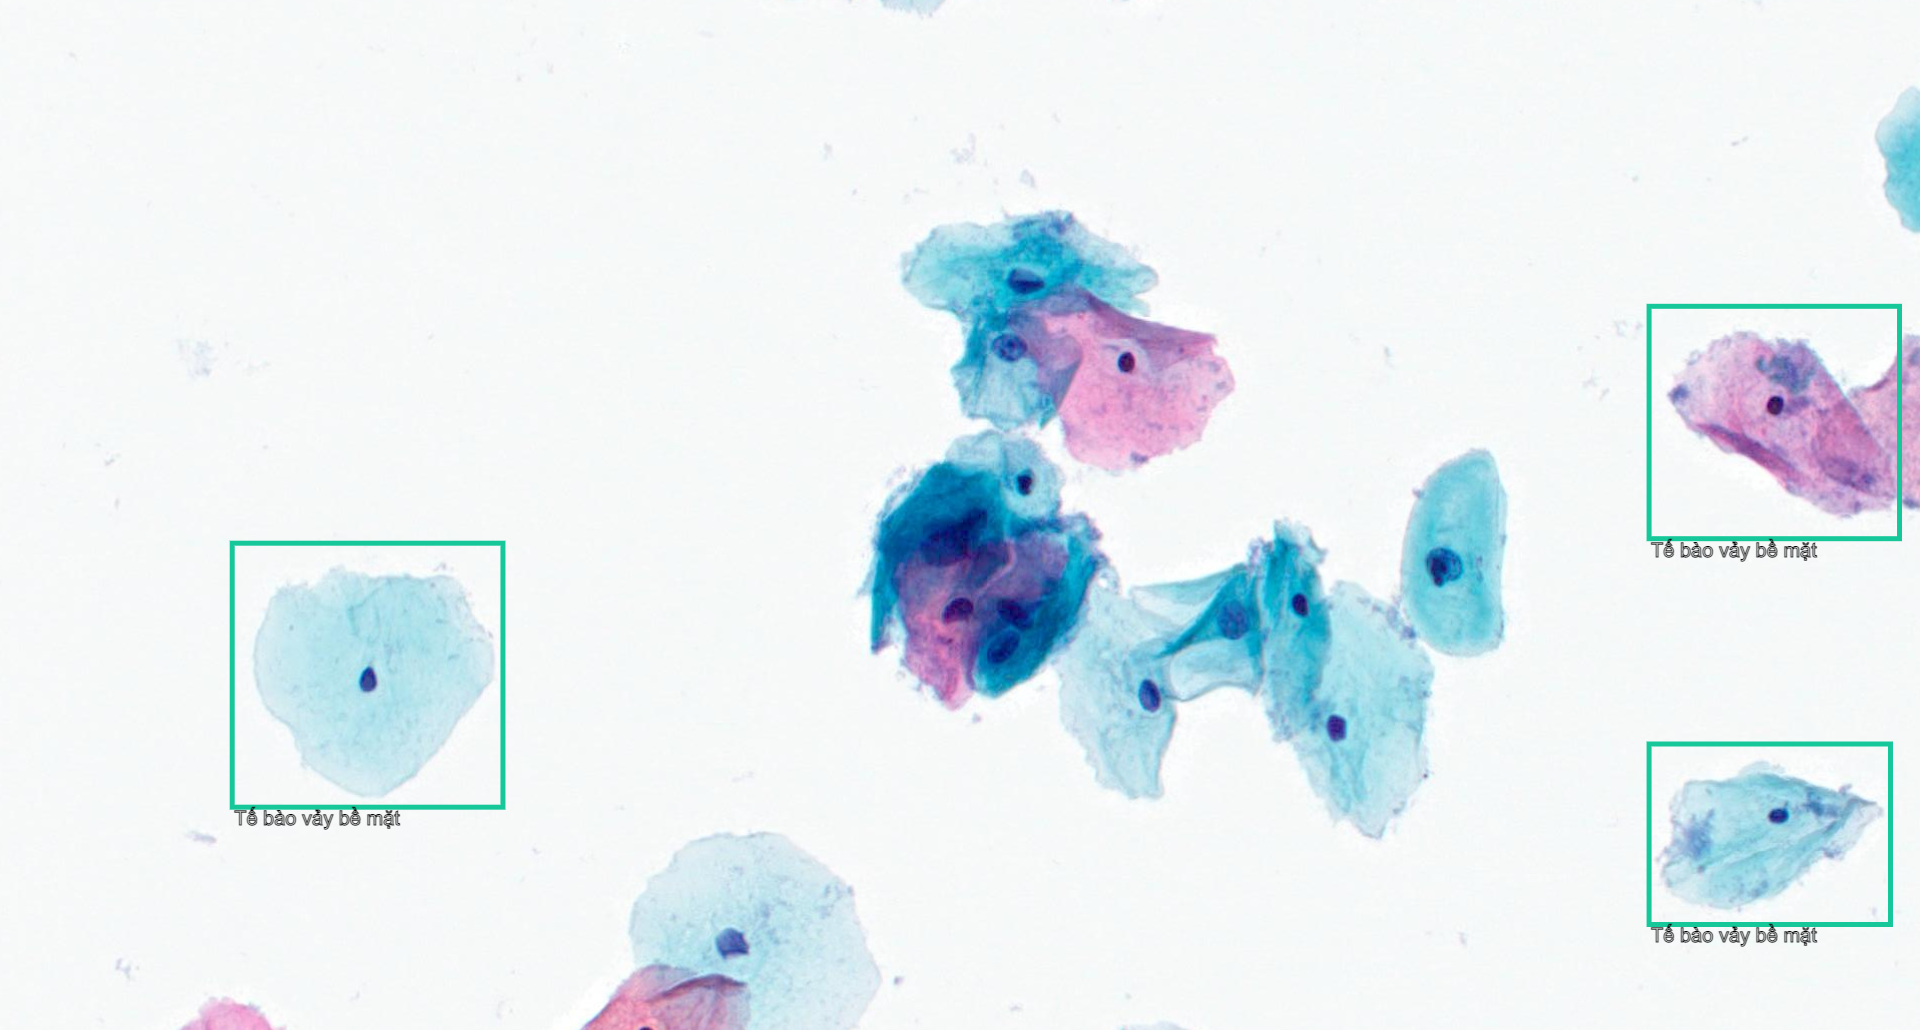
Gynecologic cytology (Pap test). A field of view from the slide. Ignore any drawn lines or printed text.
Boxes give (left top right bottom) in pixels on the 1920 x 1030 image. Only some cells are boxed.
- (232 543 503 807): superficial squamous cell(s)
- (844 193 1534 848): intermediate squamous cell(s)
- (1649 306 1900 539): superficial squamous cell(s)
- (1649 744 1890 924): superficial squamous cell(s)